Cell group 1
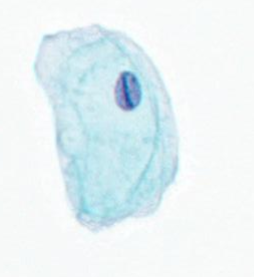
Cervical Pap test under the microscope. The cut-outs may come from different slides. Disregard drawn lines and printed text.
Finding: intermediate squamous cell(s)
Category: normal cellular component
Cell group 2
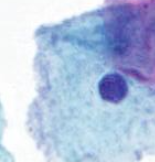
Finding: superficial squamous cell(s)
Category: normal cellular component